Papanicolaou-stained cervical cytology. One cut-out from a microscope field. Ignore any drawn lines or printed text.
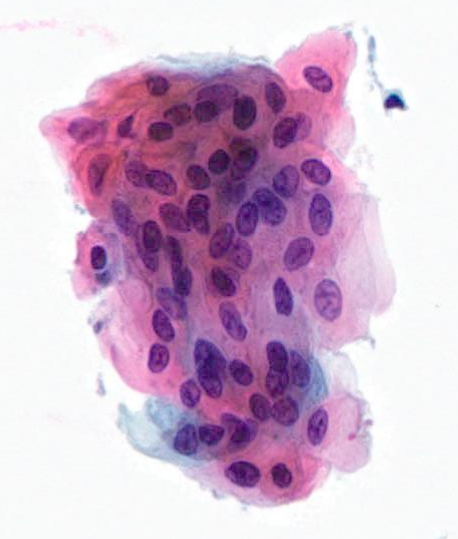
Finding: atypical squamous cells of undetermined significance (ASC-US)
Category: epithelial cell abnormality, squamous